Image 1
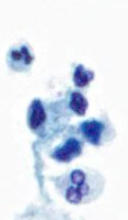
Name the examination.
Cervical Pap test under the microscope.
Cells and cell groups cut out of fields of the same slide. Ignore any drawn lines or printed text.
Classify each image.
This shows neutrophil(s).
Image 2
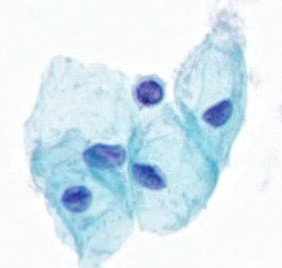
Intermediate squamous cell(s).
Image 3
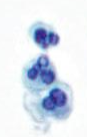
Read as neutrophil(s).
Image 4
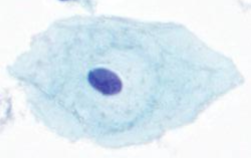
Interpretation: intermediate squamous cell(s).
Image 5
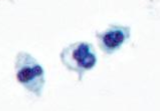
This shows neutrophil(s).